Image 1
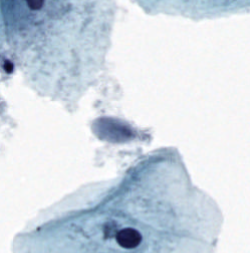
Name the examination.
Cervical Pap test under the microscope.
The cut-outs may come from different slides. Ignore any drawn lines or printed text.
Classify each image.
Interpretation: Trichomonas vaginalis.
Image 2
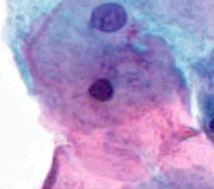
Interpretation: atypical squamous cells of undetermined significance (ASC-US).
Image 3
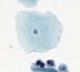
Read as superficial squamous cell(s).